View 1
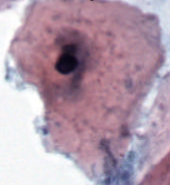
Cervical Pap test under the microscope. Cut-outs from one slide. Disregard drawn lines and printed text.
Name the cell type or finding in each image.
Interpretation: superficial squamous cell(s).
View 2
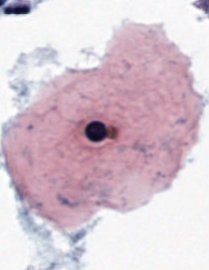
Read as superficial squamous cell(s).
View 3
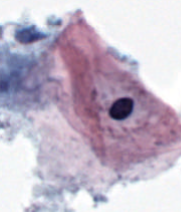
Seen here: superficial squamous cell(s) (category: normal cellular component).
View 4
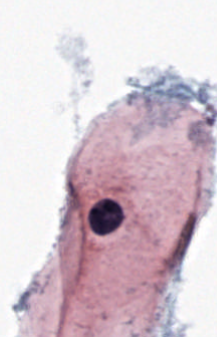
Superficial squamous cell(s).
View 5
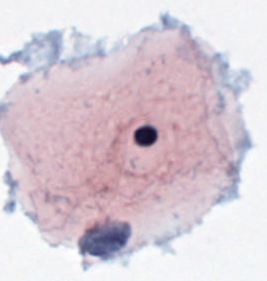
Read as superficial squamous cell(s).
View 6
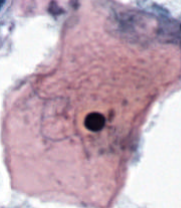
Read as superficial squamous cell(s).